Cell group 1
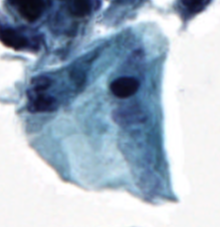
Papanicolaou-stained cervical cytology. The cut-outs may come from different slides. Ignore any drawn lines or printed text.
Intermediate squamous cell(s).
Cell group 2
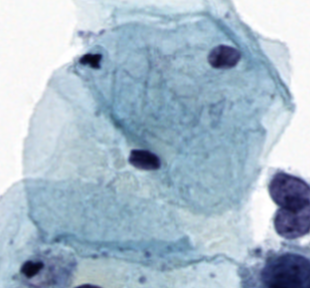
Seen here: intermediate squamous cell(s) (category: normal cellular component).
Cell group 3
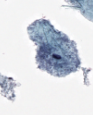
Gardnerella vaginalis (shift in flora suggestive of bacterial vaginosis).